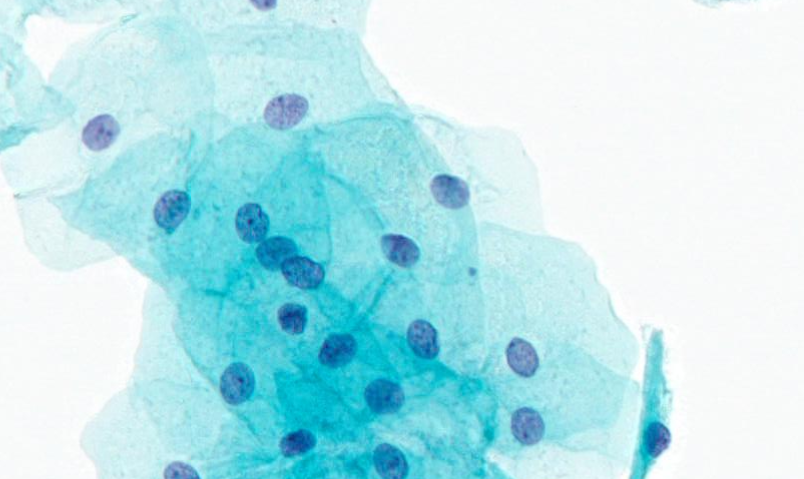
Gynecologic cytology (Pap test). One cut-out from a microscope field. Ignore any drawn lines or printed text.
Intermediate squamous cell(s).